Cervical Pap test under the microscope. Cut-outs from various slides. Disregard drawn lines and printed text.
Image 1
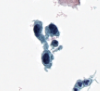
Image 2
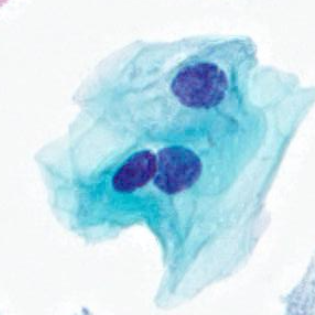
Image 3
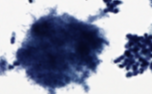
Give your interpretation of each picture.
Image 1: high-grade squamous intraepithelial lesion (HSIL)
Image 2: LSIL
Image 3: Actinomyces spp.